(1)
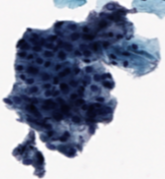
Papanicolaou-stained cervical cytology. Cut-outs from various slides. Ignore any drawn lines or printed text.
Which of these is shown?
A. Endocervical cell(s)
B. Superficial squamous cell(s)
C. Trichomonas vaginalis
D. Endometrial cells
A. Endocervical cell(s)
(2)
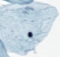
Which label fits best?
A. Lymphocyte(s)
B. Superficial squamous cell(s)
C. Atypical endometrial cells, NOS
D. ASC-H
B. Superficial squamous cell(s)